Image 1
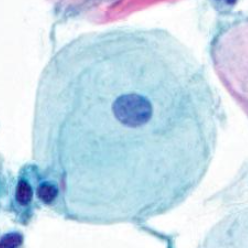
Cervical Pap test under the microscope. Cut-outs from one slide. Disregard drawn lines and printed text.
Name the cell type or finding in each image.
Intermediate squamous cell(s).
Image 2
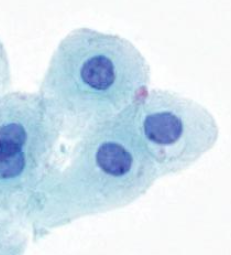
Interpretation: intermediate squamous cell(s).
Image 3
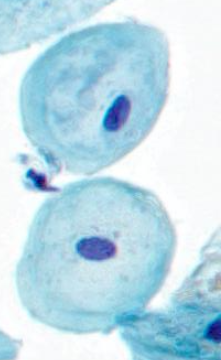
The finding here is intermediate squamous cell(s).
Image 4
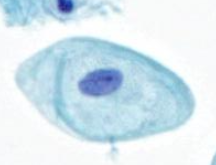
The finding here is intermediate squamous cell(s).
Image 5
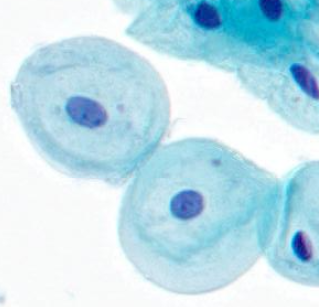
Interpretation: intermediate squamous cell(s).
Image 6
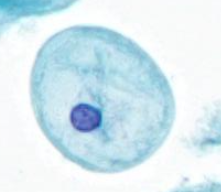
This shows intermediate squamous cell(s).
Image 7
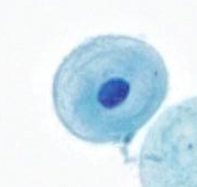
Intermediate squamous cell(s).
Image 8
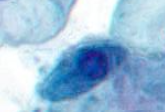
Interpretation: squamous metaplasia.